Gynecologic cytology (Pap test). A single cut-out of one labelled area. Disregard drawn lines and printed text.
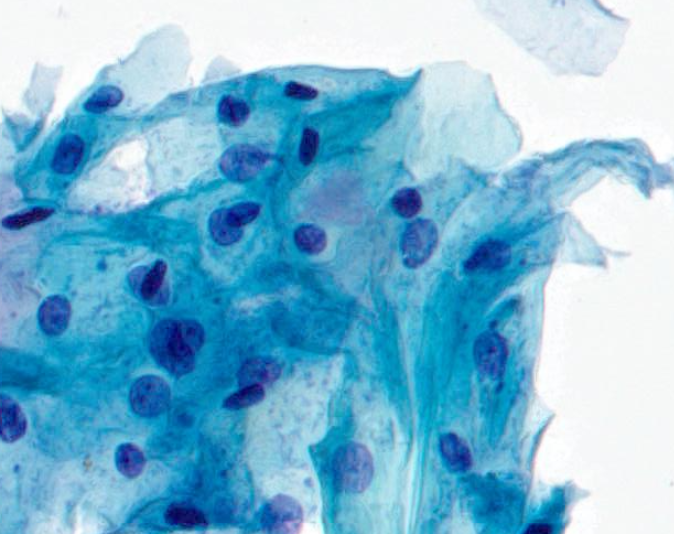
Interpretation: intermediate squamous cell(s).